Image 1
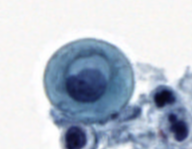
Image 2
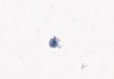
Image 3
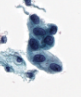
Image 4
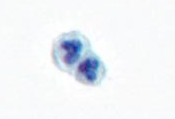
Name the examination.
Gynecologic cytology (Pap test).
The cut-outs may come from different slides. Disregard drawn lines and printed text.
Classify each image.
Image 1: squamous metaplasia
Image 2: Trichomonas vaginalis
Image 3: LSIL
Image 4: polymorphonuclear neutrophil(s)